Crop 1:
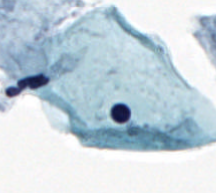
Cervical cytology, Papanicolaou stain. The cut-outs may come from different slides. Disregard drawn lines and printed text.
Interpretation: superficial squamous cell(s).
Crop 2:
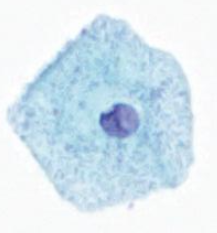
Interpretation: shift in flora suggestive of bacterial vaginosis.
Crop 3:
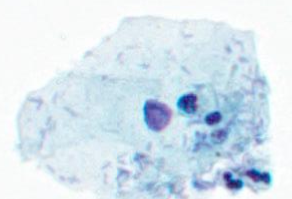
Interpretation: intermediate squamous cell(s).
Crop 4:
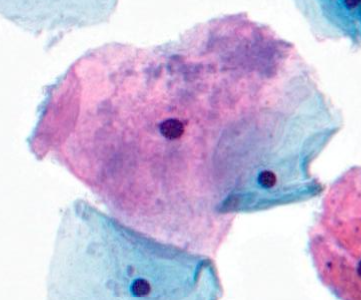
Shift in flora suggestive of bacterial vaginosis. Category: organism.
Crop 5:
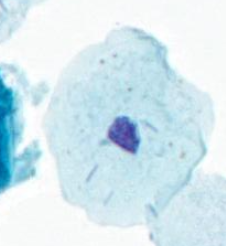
Superficial squamous cell(s). Category: normal cellular component.
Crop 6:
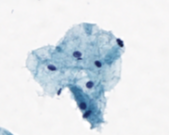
Intermediate squamous cell(s).
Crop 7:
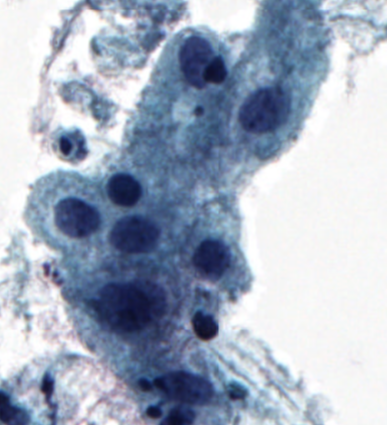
This shows parabasal cell(s).
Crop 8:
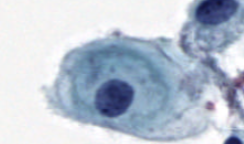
ASC-US. Category: epithelial cell abnormality, squamous.